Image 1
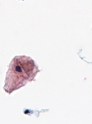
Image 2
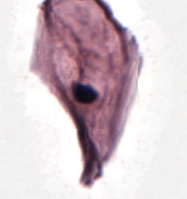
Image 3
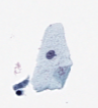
Cervical cytology, Papanicolaou stain.
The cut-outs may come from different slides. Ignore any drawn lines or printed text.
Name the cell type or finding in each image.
Image 1: superficial squamous cell(s)
Image 2: superficial squamous cell(s)
Image 3: intermediate squamous cell(s)